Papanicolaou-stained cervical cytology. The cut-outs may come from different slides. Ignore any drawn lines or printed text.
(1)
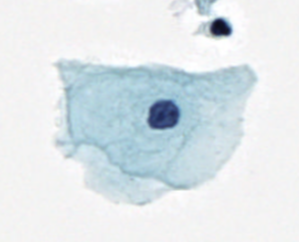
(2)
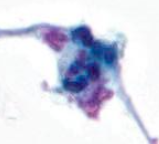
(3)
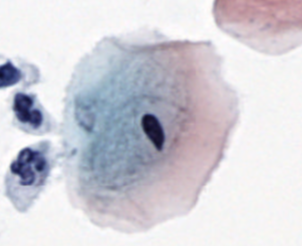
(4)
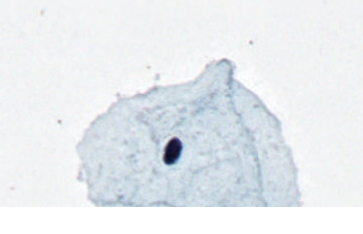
{"image_1": "intermediate squamous cell(s)", "image_2": "neutrophil(s)", "image_3": "superficial squamous cell(s)", "image_4": "intermediate squamous cell(s)"}